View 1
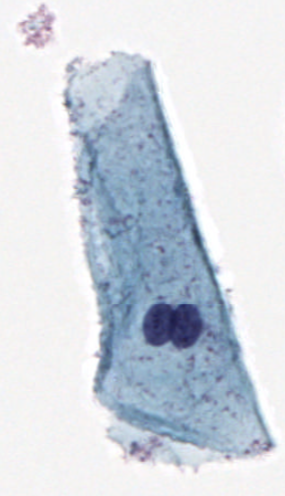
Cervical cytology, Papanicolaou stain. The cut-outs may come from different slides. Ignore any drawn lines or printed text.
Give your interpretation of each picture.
Read as intermediate squamous cell(s).
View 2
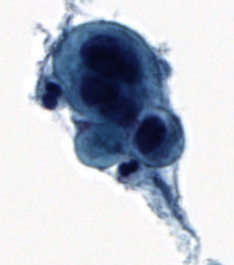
Interpretation: HSIL.